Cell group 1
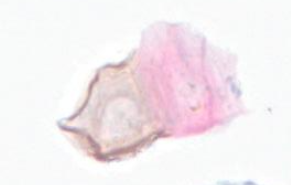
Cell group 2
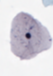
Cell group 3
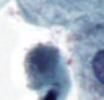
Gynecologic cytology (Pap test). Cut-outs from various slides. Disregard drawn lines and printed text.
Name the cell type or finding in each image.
Cell group 1: keratotic change
Cell group 2: superficial squamous cell(s)
Cell group 3: Trichomonas vaginalis